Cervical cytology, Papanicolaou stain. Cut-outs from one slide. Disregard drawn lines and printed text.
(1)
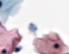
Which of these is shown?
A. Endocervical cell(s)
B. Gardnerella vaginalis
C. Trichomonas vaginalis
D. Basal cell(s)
C. Trichomonas vaginalis
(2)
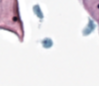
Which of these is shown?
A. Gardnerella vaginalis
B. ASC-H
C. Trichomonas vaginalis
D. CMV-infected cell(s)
C. Trichomonas vaginalis
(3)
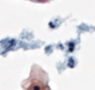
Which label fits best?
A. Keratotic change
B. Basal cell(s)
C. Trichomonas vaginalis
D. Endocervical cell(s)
C. Trichomonas vaginalis